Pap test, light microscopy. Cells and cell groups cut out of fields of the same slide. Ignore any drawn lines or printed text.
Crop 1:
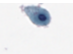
{"finding": "squamous metaplasia", "category": "non-neoplastic finding"}
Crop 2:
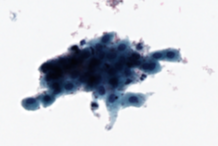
{"finding": "parabasal cell(s)", "category": "normal cellular component"}
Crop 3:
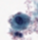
{"finding": "basal cell(s)", "category": "normal cellular component"}